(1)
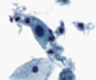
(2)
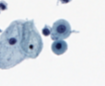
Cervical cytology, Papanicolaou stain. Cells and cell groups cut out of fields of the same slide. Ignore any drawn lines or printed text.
Image 1: squamous metaplasia
Image 2: squamous metaplasia